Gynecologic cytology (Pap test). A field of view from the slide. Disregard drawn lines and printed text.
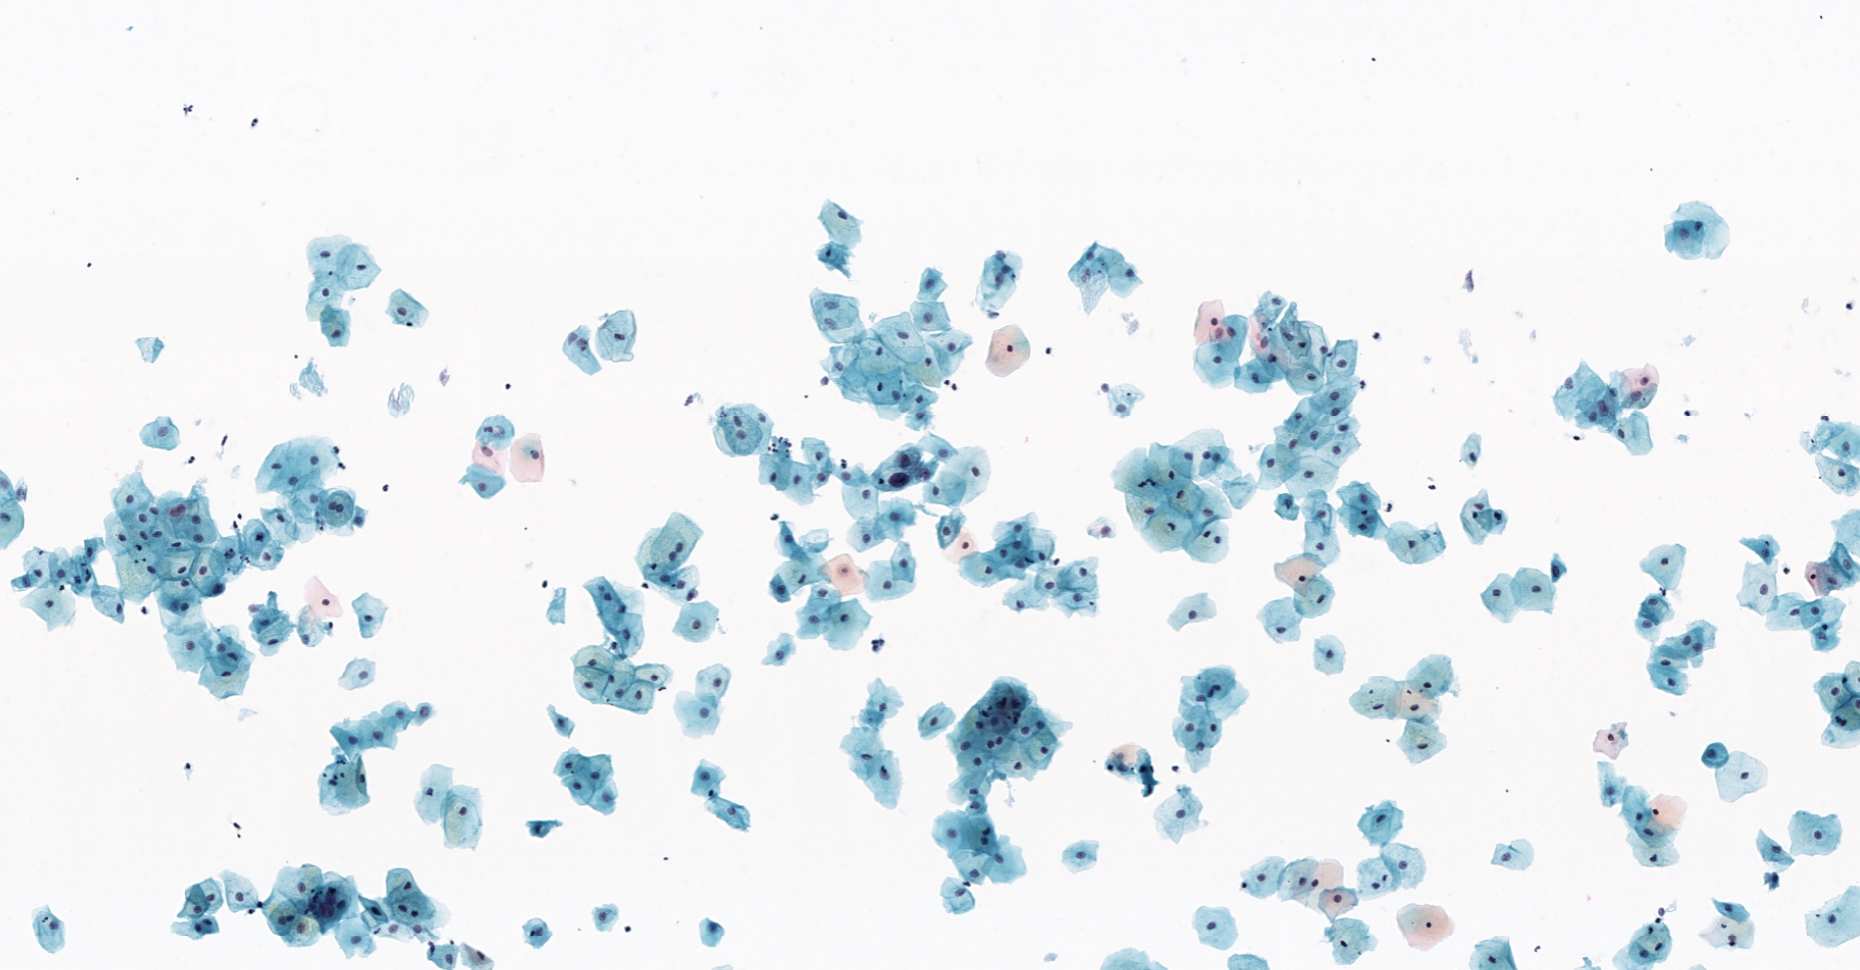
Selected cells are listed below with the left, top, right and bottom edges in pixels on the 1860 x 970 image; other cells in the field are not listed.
1. Low-grade squamous intraepithelial lesion (LSIL): left=857, top=427, right=975, bottom=506